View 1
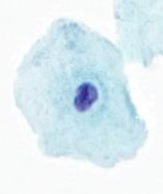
Papanicolaou-stained cervical cytology.
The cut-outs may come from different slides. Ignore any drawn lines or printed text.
Intermediate squamous cell(s).
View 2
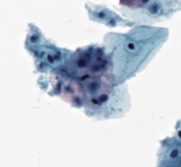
This shows Trichomonas vaginalis.
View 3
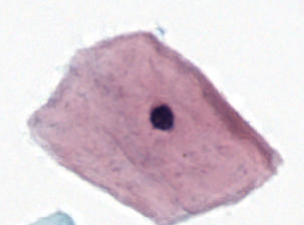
The finding here is superficial squamous cell(s).
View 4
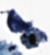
Gardnerella vaginalis (shift in flora suggestive of bacterial vaginosis). Category: organism.
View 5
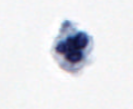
Interpretation: polymorphonuclear neutrophil(s).